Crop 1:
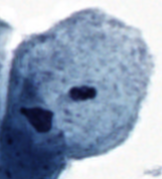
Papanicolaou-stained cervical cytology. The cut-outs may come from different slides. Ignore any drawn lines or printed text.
The finding here is intermediate squamous cell(s).
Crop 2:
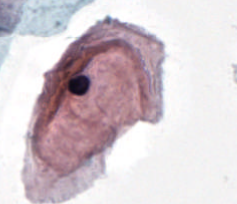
Read as superficial squamous cell(s).
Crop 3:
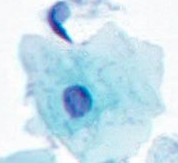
The finding here is intermediate squamous cell(s).
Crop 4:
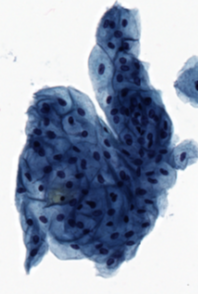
Interpretation: intermediate squamous cell(s).
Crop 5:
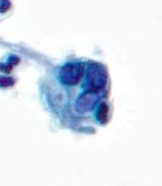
This shows high-grade squamous intraepithelial lesion (HSIL).